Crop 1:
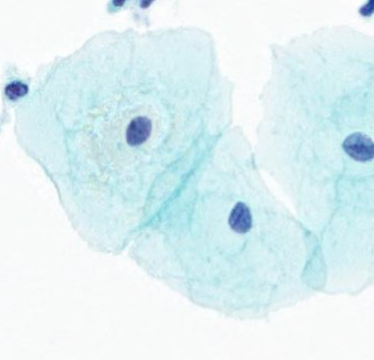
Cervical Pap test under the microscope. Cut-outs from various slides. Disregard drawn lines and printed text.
The finding here is intermediate squamous cell(s).
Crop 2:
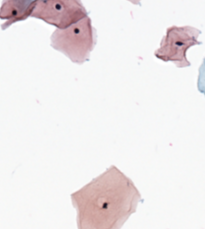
The finding here is superficial squamous cell(s).
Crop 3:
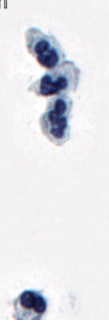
The finding here is neutrophil(s).
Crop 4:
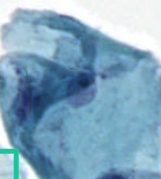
Intermediate squamous cell(s). Category: normal cellular component.